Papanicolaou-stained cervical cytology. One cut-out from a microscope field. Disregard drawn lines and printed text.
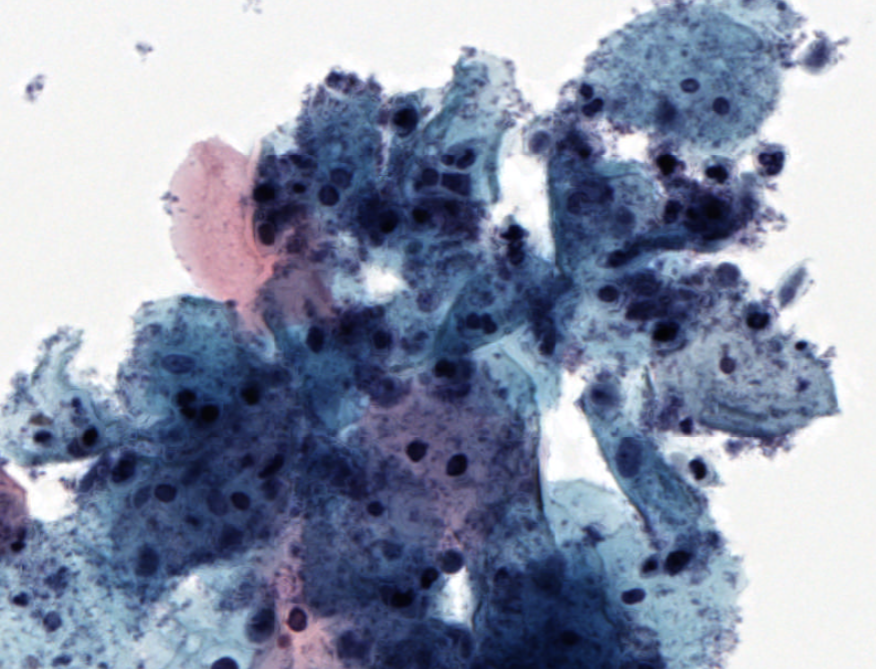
Finding: Gardnerella vaginalis
Category: organism